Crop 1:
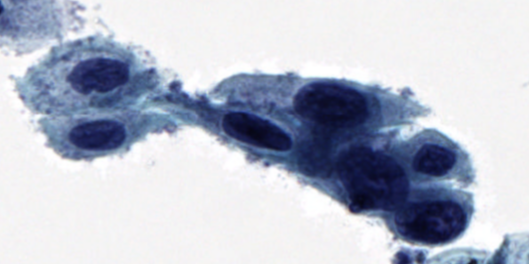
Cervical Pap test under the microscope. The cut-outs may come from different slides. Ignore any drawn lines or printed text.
Atypical squamous cells, cannot exclude HSIL (ASC-H).
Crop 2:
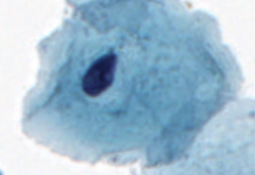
Seen here: intermediate squamous cell(s) (category: normal cellular component).